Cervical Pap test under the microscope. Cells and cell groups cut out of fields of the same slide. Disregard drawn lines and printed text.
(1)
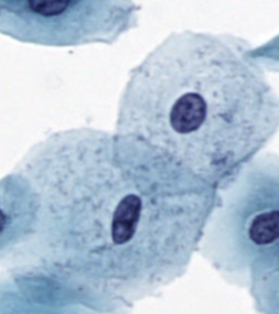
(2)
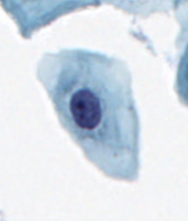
Image 1: intermediate squamous cell(s)
Image 2: intermediate squamous cell(s)